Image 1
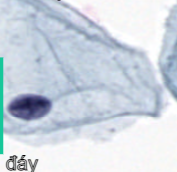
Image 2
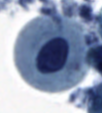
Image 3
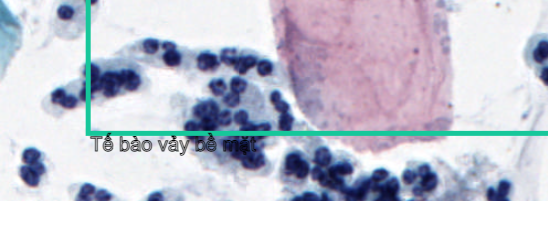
Gynecologic cytology (Pap test).
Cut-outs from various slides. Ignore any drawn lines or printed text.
Image 1: intermediate squamous cell(s)
Image 2: parabasal cell(s)
Image 3: polymorphonuclear neutrophil(s)